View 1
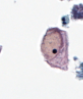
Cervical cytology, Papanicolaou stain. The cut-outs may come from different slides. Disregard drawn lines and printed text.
Superficial squamous cell(s).
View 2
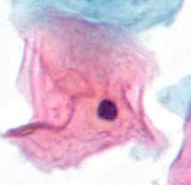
Superficial squamous cell(s).
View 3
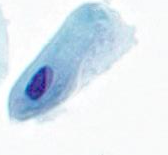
ASC-US.